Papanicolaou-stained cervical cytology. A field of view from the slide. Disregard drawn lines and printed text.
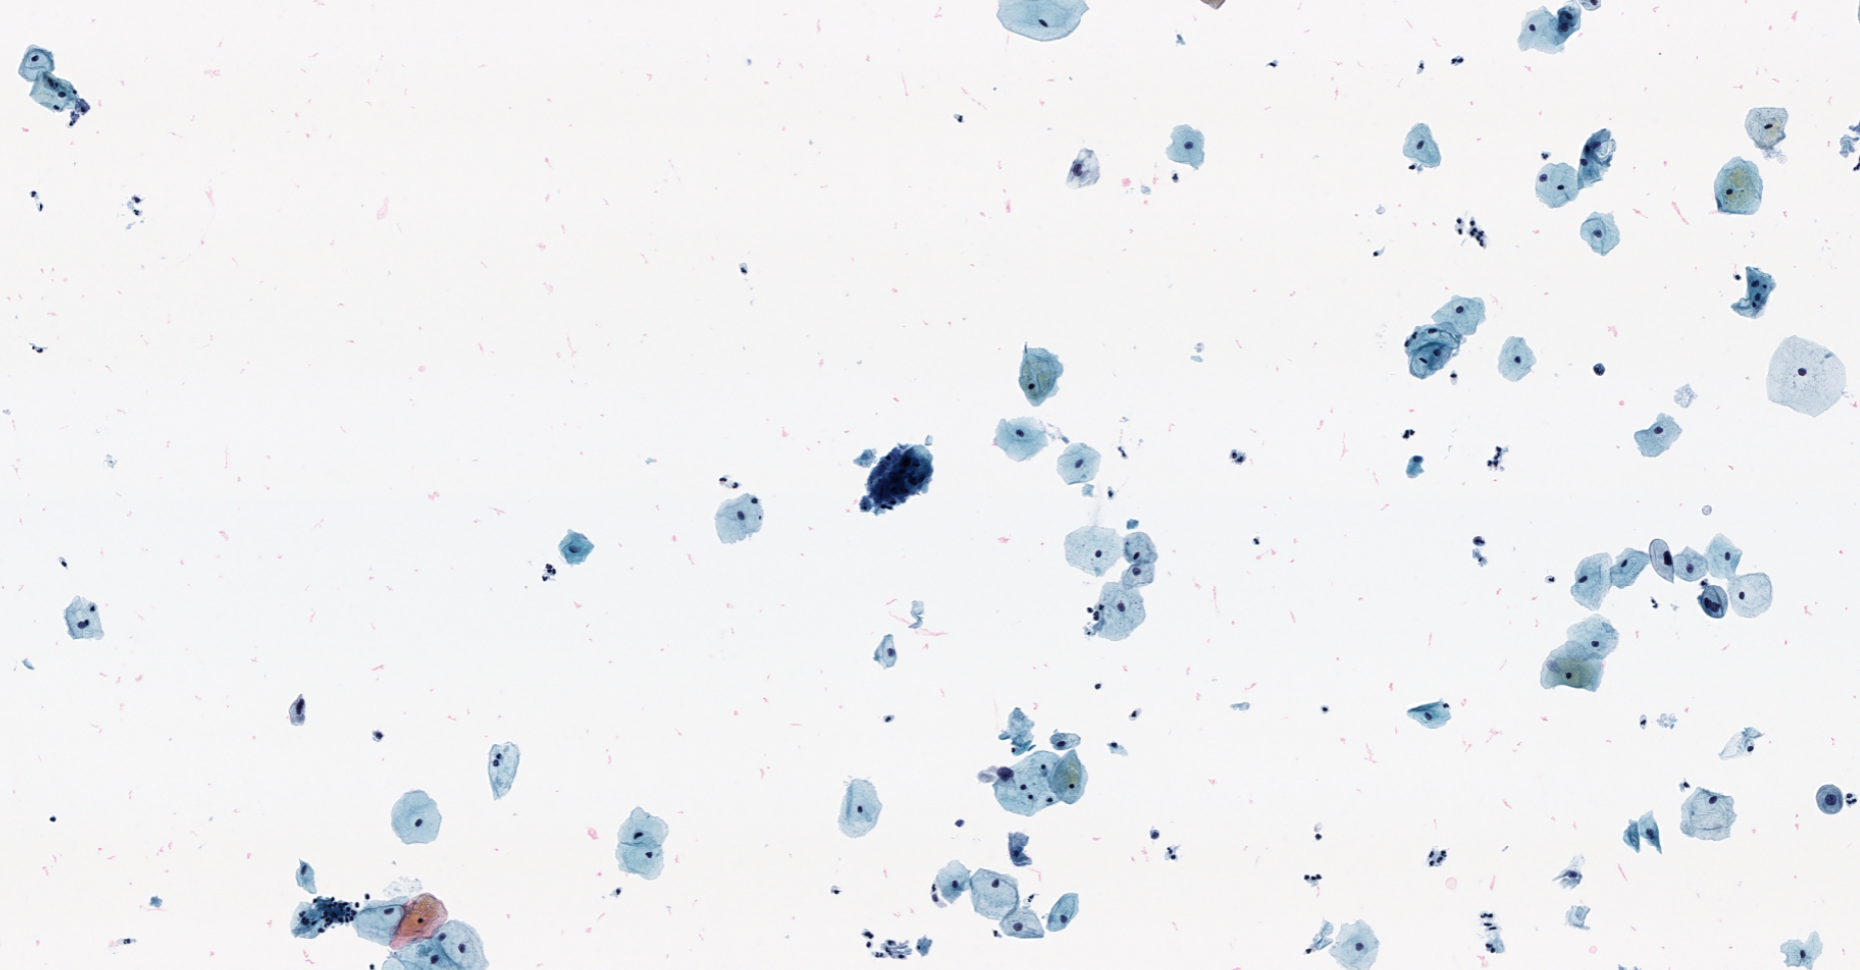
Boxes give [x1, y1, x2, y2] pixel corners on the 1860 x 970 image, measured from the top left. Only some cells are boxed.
1. Atypical squamous cells, cannot exclude HSIL (ASC-H): [798, 407, 1005, 591]
2. Pregnancy-associated change: [983, 335, 1111, 414]